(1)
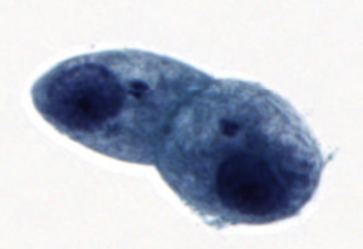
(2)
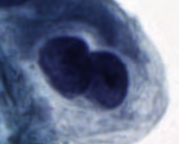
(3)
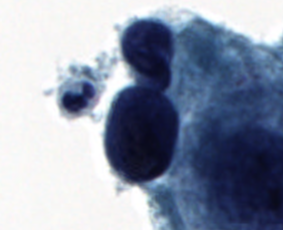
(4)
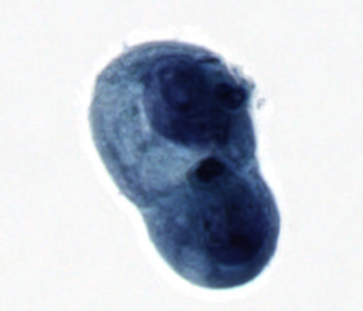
Papanicolaou-stained cervical cytology.
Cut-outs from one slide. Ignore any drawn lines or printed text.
Image 1: parabasal cell(s)
Image 2: ASC-H
Image 3: ASC-H
Image 4: atypical glandular cells, favor neoplastic